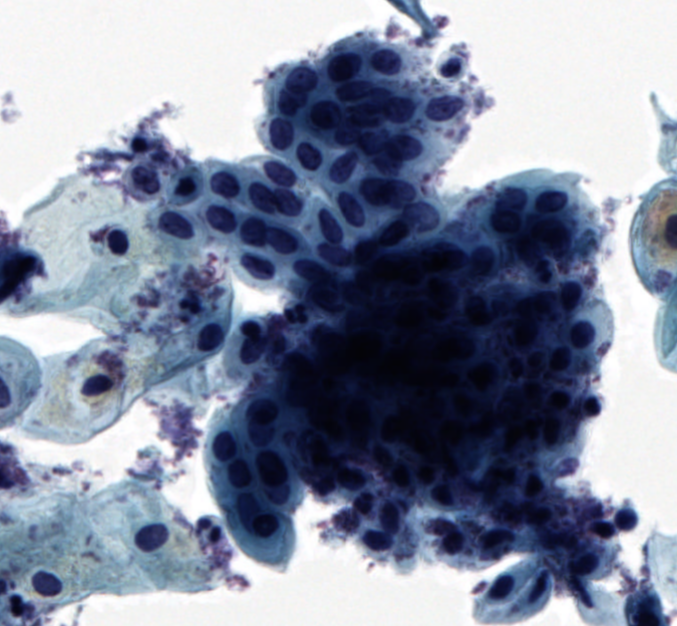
Cervical Pap test under the microscope.
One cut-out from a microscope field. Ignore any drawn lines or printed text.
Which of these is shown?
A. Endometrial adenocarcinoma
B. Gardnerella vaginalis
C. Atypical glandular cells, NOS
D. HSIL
D. HSIL